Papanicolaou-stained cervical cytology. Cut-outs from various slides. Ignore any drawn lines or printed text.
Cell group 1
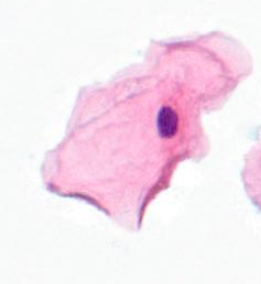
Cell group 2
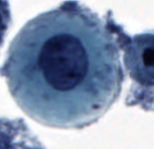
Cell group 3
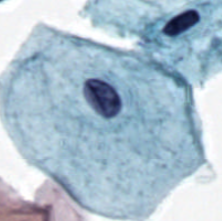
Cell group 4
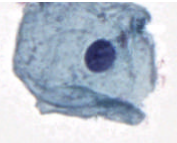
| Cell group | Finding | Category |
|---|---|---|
| 1 | superficial squamous cell(s) | normal cellular component |
| 2 | parabasal cell(s) | normal cellular component |
| 3 | intermediate squamous cell(s) | normal cellular component |
| 4 | intermediate squamous cell(s) | normal cellular component |